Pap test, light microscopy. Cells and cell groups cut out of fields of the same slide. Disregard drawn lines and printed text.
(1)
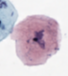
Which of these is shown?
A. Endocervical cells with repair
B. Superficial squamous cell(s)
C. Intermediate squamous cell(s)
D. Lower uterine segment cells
B. Superficial squamous cell(s)
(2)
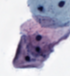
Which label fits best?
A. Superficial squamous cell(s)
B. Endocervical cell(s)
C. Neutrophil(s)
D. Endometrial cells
A. Superficial squamous cell(s)